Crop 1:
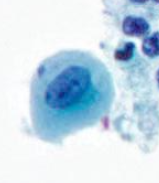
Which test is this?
Pap test, light microscopy.
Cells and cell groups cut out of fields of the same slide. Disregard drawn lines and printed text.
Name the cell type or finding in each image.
Seen here: squamous metaplasia (category: non-neoplastic finding).
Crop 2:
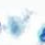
This shows Trichomonas vaginalis.
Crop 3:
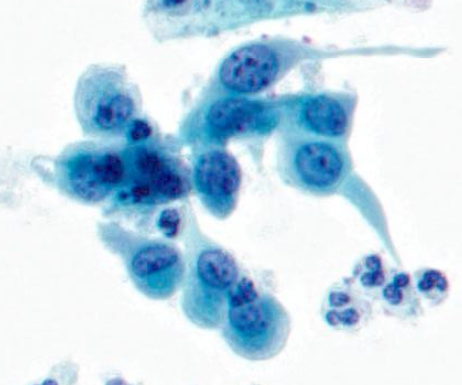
The finding here is squamous metaplasia.
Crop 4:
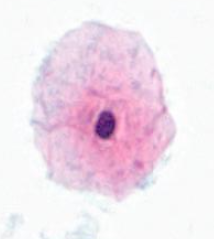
This shows superficial squamous cell(s).
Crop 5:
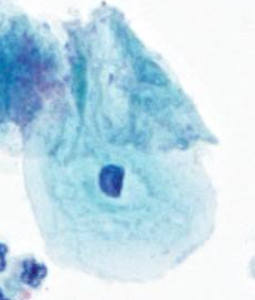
Superficial squamous cell(s). Category: normal cellular component.